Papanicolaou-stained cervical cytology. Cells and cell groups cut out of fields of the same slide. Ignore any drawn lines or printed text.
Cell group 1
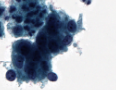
{"finding": "HSIL", "category": "epithelial cell abnormality, squamous"}
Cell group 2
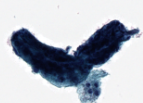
{"finding": "HSIL", "category": "epithelial cell abnormality, squamous"}
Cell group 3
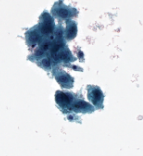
{"finding": "HSIL", "category": "epithelial cell abnormality, squamous"}
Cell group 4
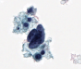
{"finding": "HSIL", "category": "epithelial cell abnormality, squamous"}